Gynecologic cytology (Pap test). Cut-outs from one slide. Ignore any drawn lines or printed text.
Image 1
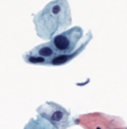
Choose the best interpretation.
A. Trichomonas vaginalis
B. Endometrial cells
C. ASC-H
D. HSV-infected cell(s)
C. ASC-H
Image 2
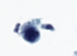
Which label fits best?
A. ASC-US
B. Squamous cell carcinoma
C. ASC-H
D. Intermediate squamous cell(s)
C. ASC-H